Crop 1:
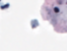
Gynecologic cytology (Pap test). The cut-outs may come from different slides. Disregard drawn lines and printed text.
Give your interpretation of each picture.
Trichomonas vaginalis.
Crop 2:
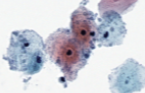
Shift in flora suggestive of bacterial vaginosis.
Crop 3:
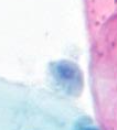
The finding here is Trichomonas vaginalis.
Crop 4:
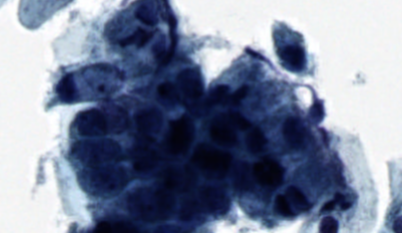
Endocervical cell(s).
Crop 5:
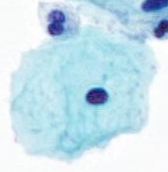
The finding here is intermediate squamous cell(s).